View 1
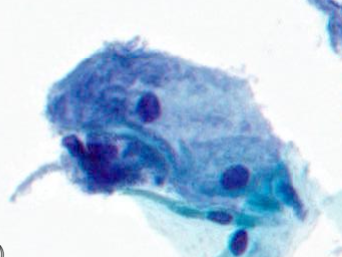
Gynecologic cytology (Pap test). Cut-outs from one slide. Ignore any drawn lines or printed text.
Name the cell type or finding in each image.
Read as shift in flora suggestive of bacterial vaginosis.
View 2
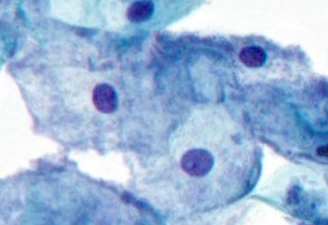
Shift in flora suggestive of bacterial vaginosis.
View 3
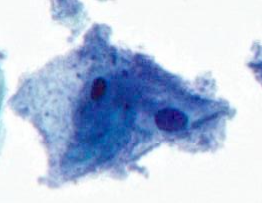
Shift in flora suggestive of bacterial vaginosis.
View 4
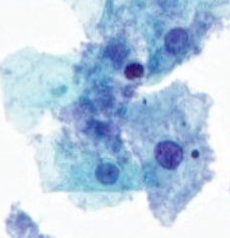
Shift in flora suggestive of bacterial vaginosis.